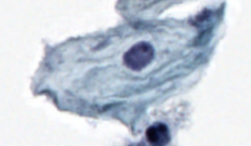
Cervical Pap test under the microscope.
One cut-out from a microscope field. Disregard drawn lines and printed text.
Finding: intermediate squamous cell(s)
Category: normal cellular component